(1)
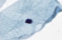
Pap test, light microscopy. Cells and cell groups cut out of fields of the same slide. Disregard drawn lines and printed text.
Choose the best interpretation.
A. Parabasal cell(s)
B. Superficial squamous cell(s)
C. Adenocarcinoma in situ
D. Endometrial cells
B. Superficial squamous cell(s)
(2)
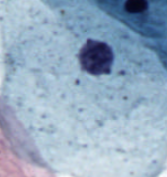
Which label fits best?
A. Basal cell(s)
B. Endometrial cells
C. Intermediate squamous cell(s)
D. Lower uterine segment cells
C. Intermediate squamous cell(s)